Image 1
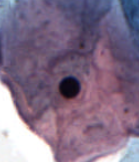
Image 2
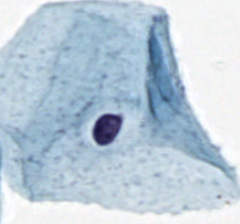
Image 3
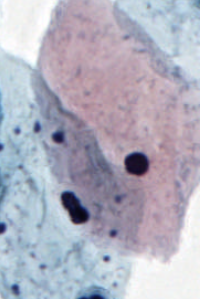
Papanicolaou-stained cervical cytology.
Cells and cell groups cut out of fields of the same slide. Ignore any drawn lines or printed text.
{"image_1": "superficial squamous cell(s)", "image_2": "intermediate squamous cell(s)", "image_3": "superficial squamous cell(s)"}